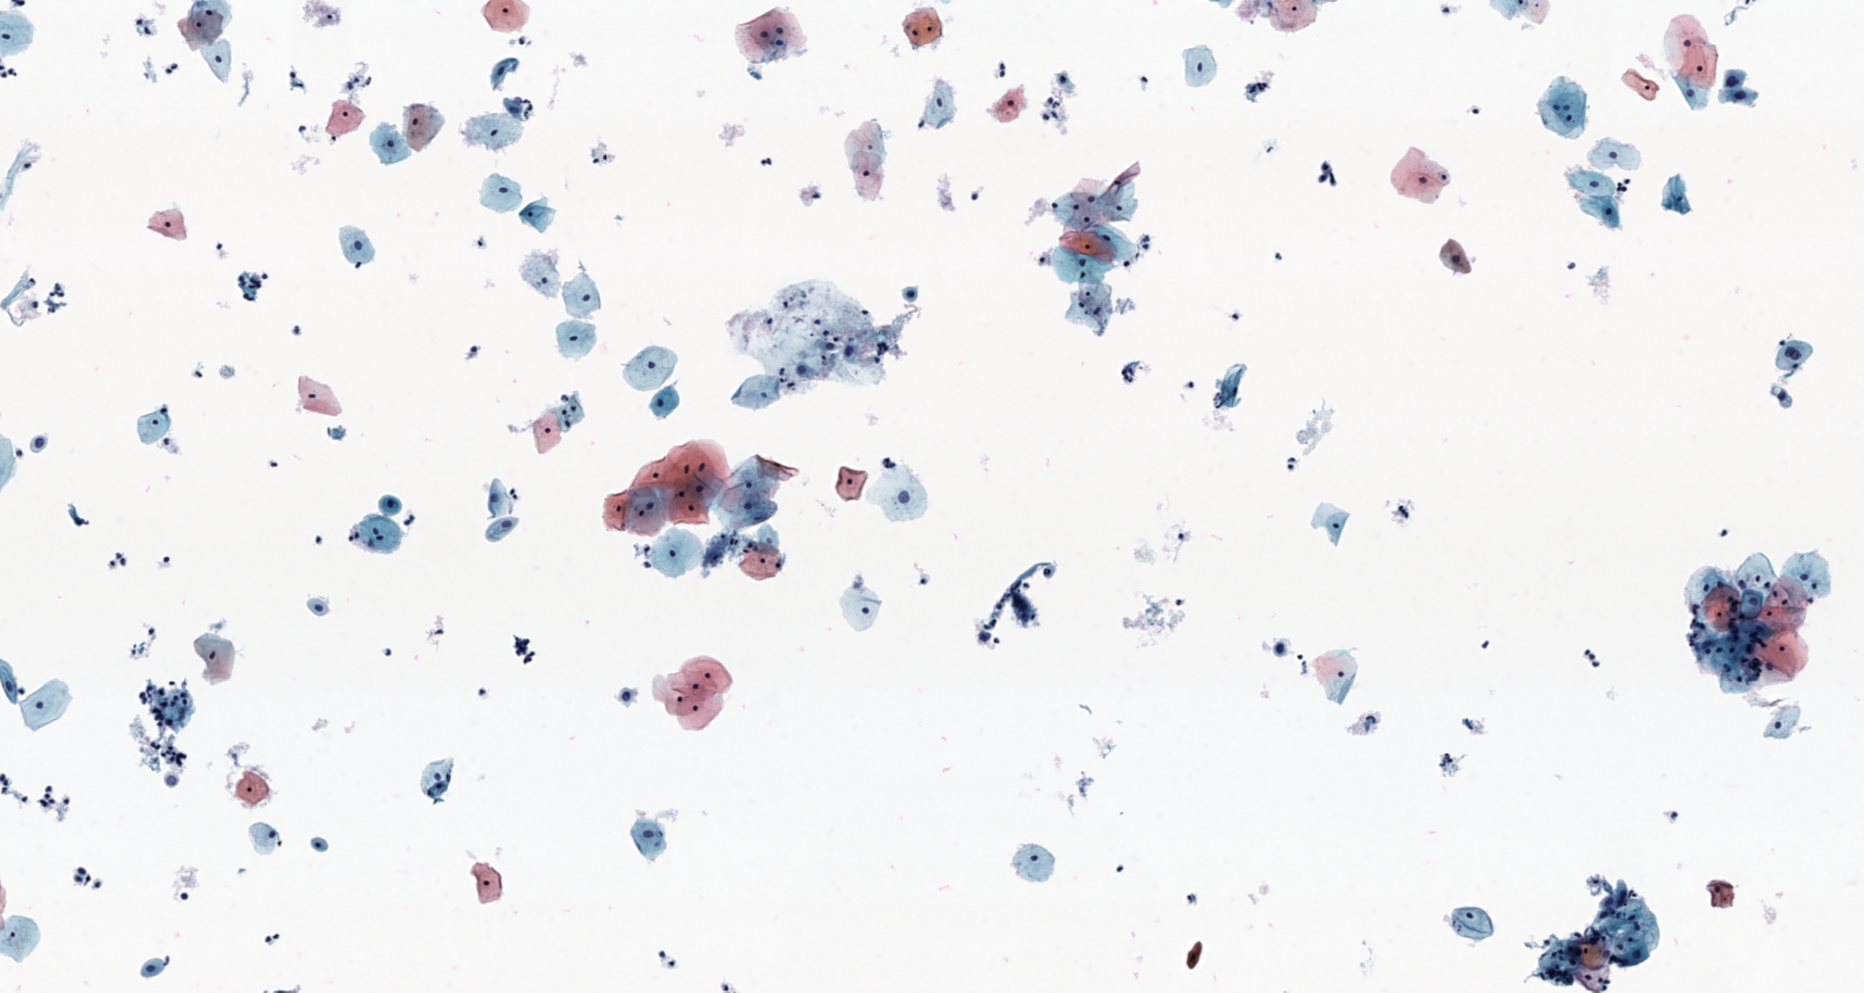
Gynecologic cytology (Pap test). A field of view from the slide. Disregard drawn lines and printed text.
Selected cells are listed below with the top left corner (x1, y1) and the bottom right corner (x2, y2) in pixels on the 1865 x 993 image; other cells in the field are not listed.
- x1=125, y1=678, x2=228, y2=768: neutrophil(s)
- x1=442, y1=50, x2=577, y2=136: squamous metaplasia
- x1=608, y1=429, x2=756, y2=533: superficial squamous cell(s)
- x1=1675, y1=33, x2=1830, y2=148: LSIL